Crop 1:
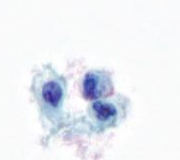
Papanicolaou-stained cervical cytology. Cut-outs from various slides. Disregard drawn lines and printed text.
This shows neutrophil(s).
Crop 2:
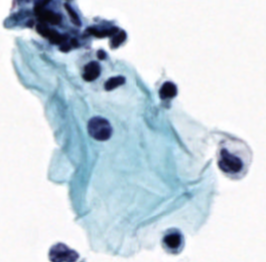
Intermediate squamous cell(s).
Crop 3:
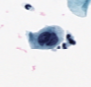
Interpretation: ASC-H.
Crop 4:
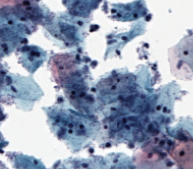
The finding here is Gardnerella vaginalis (shift in flora suggestive of bacterial vaginosis).
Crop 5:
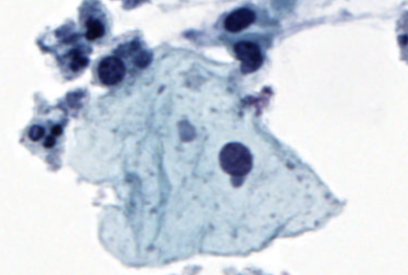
Intermediate squamous cell(s).
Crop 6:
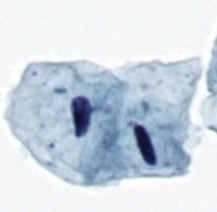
Read as intermediate squamous cell(s).
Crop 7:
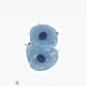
Interpretation: parabasal cell(s).
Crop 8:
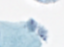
Interpretation: Trichomonas vaginalis.